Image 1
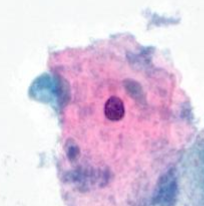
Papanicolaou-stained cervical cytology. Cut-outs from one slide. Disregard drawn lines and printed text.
Superficial squamous cell(s).
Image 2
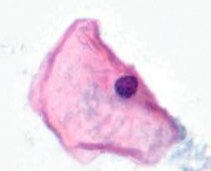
The finding here is superficial squamous cell(s).
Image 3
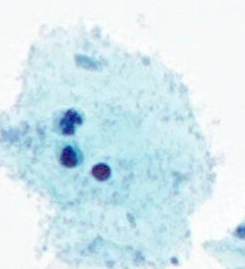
This shows superficial squamous cell(s).